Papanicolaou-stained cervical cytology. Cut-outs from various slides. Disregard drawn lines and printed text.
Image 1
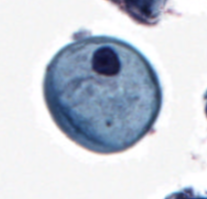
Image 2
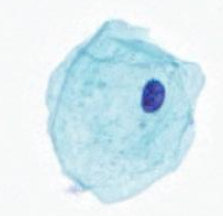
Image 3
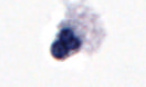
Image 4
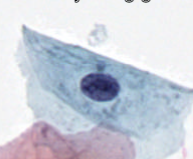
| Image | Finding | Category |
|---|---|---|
| 1 | atypical squamous cells of undetermined significance (ASC-US) | epithelial cell abnormality, squamous |
| 2 | intermediate squamous cell(s) | normal cellular component |
| 3 | neutrophil(s) | - |
| 4 | intermediate squamous cell(s) | normal cellular component |